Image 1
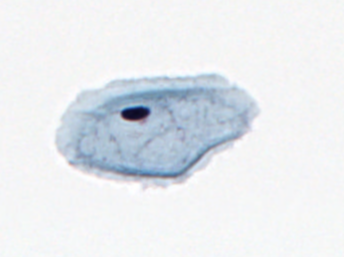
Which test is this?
Cervical Pap test under the microscope.
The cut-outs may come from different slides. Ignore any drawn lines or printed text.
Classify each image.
This shows superficial squamous cell(s).
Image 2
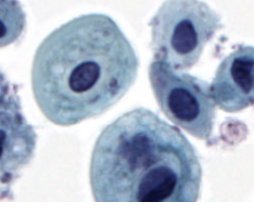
This shows parabasal cell(s).
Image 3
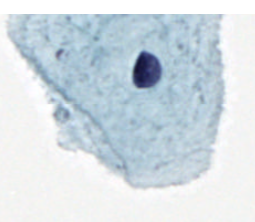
Intermediate squamous cell(s). Category: normal cellular component.